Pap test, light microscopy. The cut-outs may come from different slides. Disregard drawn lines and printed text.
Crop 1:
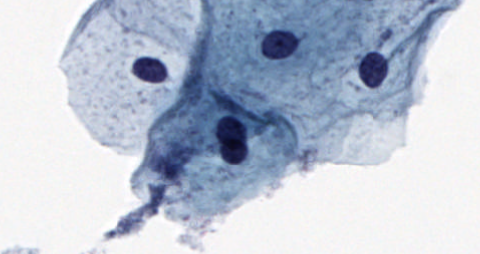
Interpretation: intermediate squamous cell(s).
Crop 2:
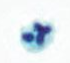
Interpretation: polymorphonuclear neutrophil(s).
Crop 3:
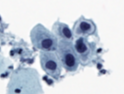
This shows ASC-H.